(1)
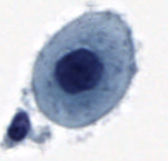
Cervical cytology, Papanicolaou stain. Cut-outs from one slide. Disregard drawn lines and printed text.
Seen here: squamous metaplasia (category: non-neoplastic finding).
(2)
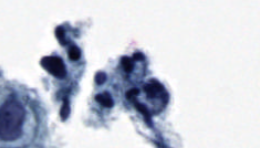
Neutrophil(s).
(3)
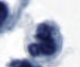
Read as neutrophil(s).
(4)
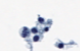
Interpretation: neutrophil(s).
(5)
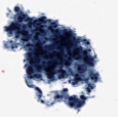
This shows neutrophil(s).
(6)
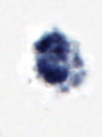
Read as neutrophil(s).